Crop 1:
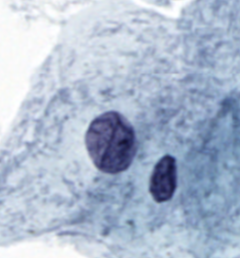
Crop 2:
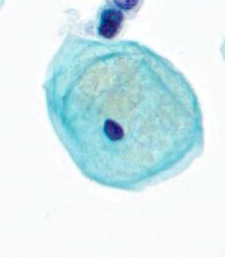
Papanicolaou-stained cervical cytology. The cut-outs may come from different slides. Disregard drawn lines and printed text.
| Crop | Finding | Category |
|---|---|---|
| 1 | atypical squamous cells of undetermined significance (ASC-US) | epithelial cell abnormality, squamous |
| 2 | superficial squamous cell(s) | normal cellular component |